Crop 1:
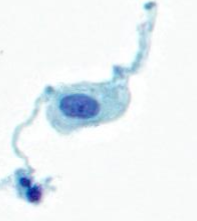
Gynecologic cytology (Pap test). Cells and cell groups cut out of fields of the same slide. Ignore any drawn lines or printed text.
Read as parabasal cell(s).
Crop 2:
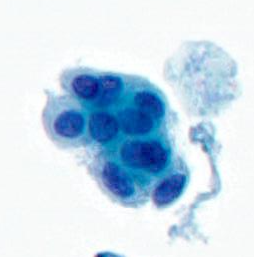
Squamous metaplasia.
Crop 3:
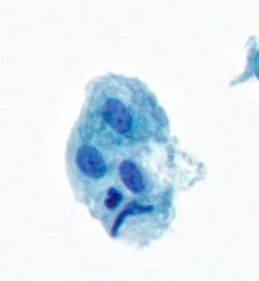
Squamous metaplasia. Category: non-neoplastic finding.